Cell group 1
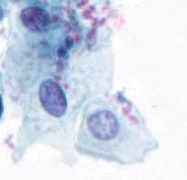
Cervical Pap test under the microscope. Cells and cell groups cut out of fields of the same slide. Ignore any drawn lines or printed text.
{"finding": "ASC-US", "category": "epithelial cell abnormality, squamous"}
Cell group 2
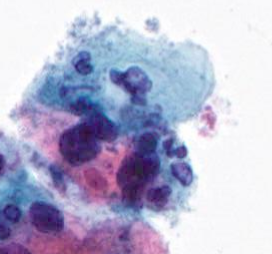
{"finding": "squamous cell carcinoma", "category": "epithelial cell abnormality, squamous"}
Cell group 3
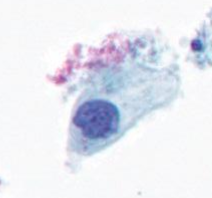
{"finding": "LSIL", "category": "epithelial cell abnormality, squamous"}
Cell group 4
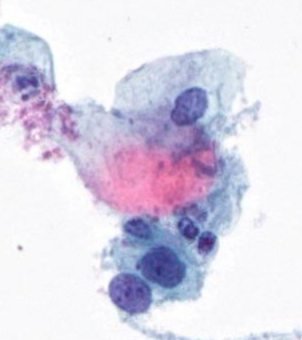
{"finding": "LSIL", "category": "epithelial cell abnormality, squamous"}
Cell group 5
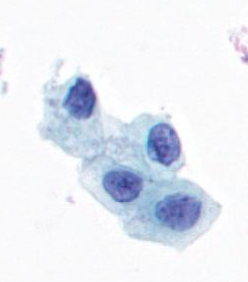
{"finding": "LSIL", "category": "epithelial cell abnormality, squamous"}
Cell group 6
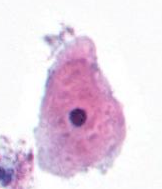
{"finding": "superficial squamous cell(s)", "category": "normal cellular component"}